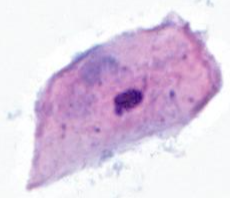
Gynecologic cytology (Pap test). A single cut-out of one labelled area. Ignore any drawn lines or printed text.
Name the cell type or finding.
Superficial squamous cell(s). Category: normal cellular component.